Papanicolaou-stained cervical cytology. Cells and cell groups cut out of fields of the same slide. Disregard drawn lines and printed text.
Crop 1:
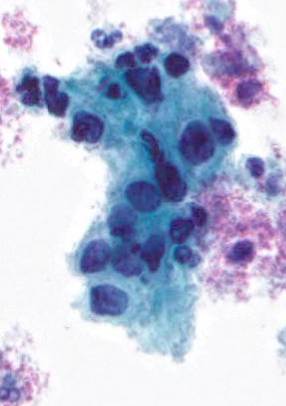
{"finding": "LSIL", "category": "epithelial cell abnormality, squamous"}
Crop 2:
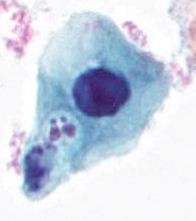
{"finding": "ASC-H", "category": "epithelial cell abnormality, squamous"}